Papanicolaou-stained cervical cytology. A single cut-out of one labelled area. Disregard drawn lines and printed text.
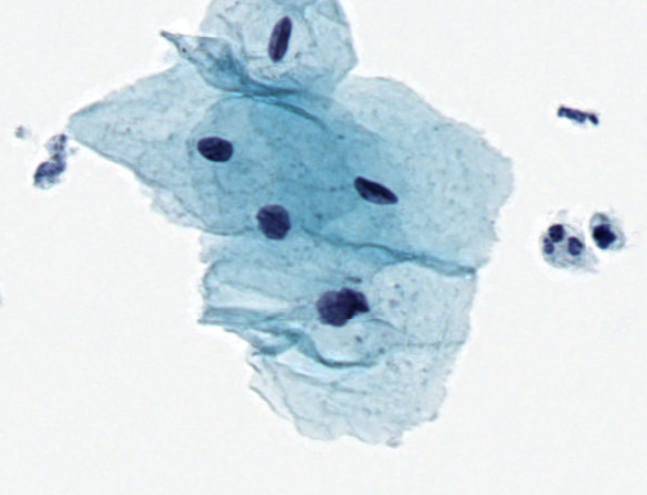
{"finding": "intermediate squamous cell(s)", "category": "normal cellular component"}